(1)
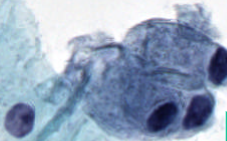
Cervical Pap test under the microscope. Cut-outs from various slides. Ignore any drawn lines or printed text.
{"finding": "endocervical cell(s)", "category": "normal cellular component"}
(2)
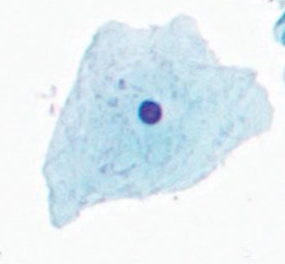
{"finding": "superficial squamous cell(s)", "category": "normal cellular component"}